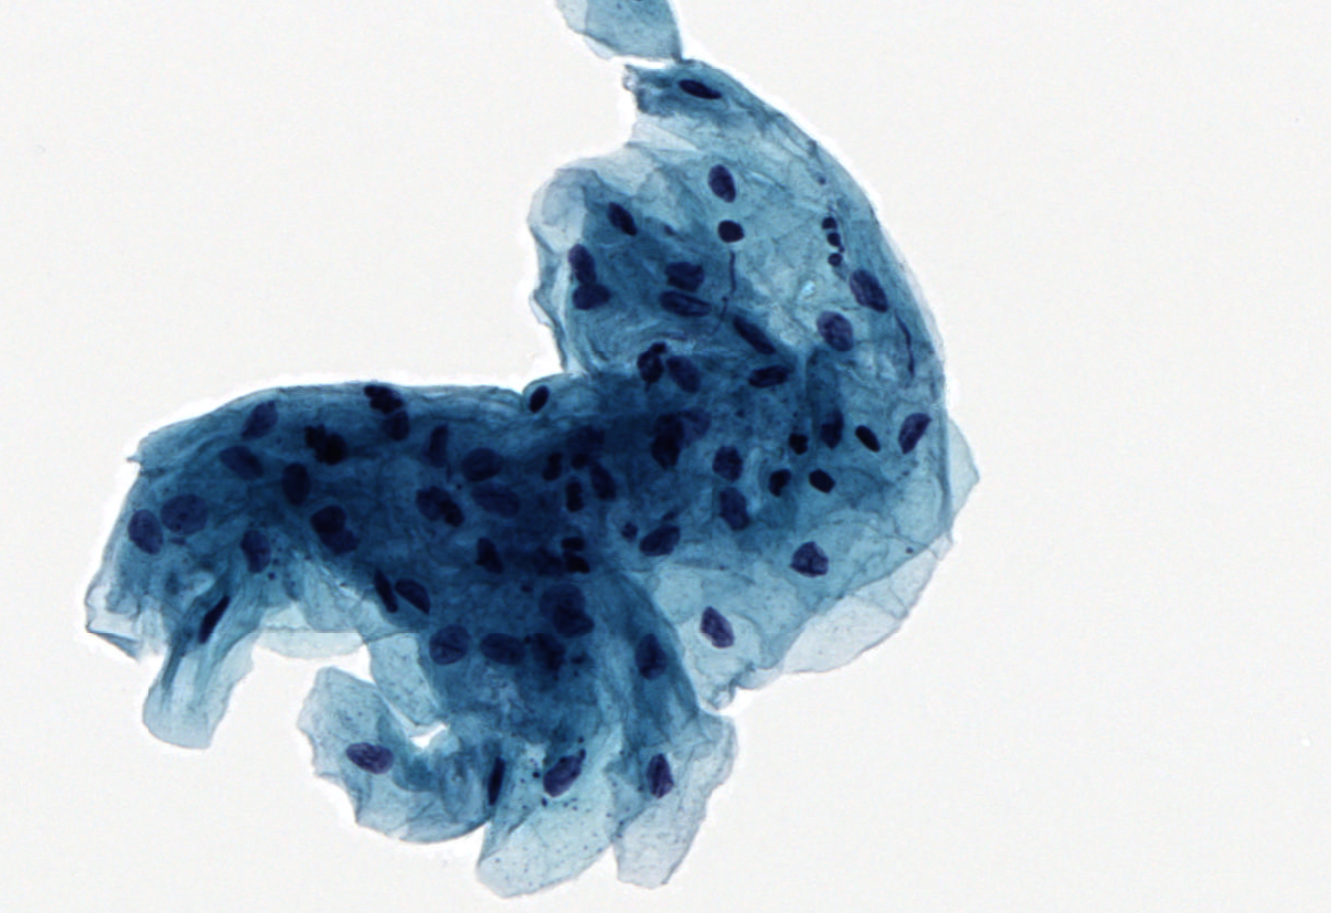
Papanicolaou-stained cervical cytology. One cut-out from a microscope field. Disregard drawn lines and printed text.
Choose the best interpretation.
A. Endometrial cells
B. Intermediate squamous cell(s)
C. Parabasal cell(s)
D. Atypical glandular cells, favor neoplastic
B. Intermediate squamous cell(s)